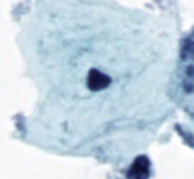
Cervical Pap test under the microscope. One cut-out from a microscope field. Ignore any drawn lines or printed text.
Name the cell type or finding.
Seen here: superficial squamous cell(s) (category: normal cellular component).